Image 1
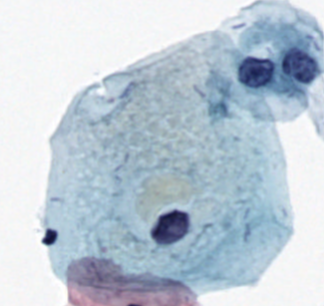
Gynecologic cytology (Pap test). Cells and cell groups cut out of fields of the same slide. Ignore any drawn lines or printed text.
The finding here is intermediate squamous cell(s).
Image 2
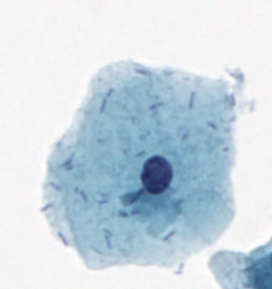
This shows intermediate squamous cell(s).
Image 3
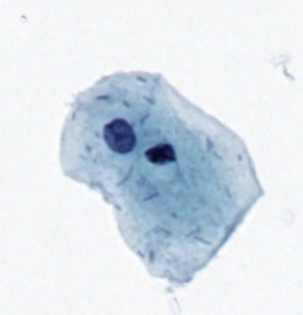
This shows intermediate squamous cell(s).
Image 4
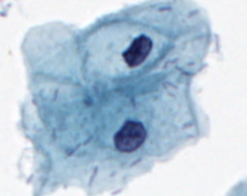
Intermediate squamous cell(s).